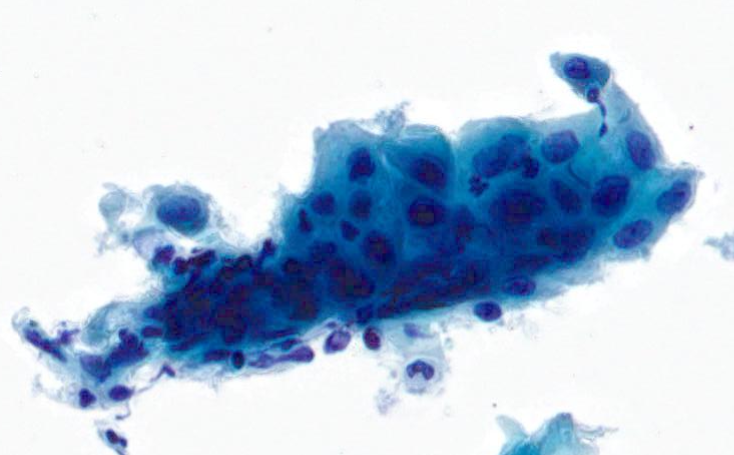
Gynecologic cytology (Pap test).
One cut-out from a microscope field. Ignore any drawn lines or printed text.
Read as squamous metaplasia.